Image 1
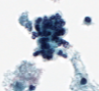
Cervical Pap test under the microscope.
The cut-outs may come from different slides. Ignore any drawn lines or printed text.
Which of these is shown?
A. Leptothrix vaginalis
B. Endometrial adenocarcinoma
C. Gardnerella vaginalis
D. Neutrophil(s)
D. Neutrophil(s)
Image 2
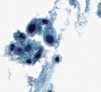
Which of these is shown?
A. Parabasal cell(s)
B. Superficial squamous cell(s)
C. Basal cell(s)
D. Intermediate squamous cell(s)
A. Parabasal cell(s)
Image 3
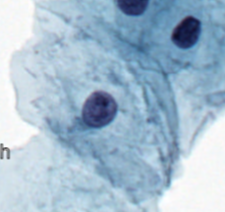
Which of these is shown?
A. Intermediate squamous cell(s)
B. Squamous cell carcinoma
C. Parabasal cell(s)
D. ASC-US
A. Intermediate squamous cell(s)